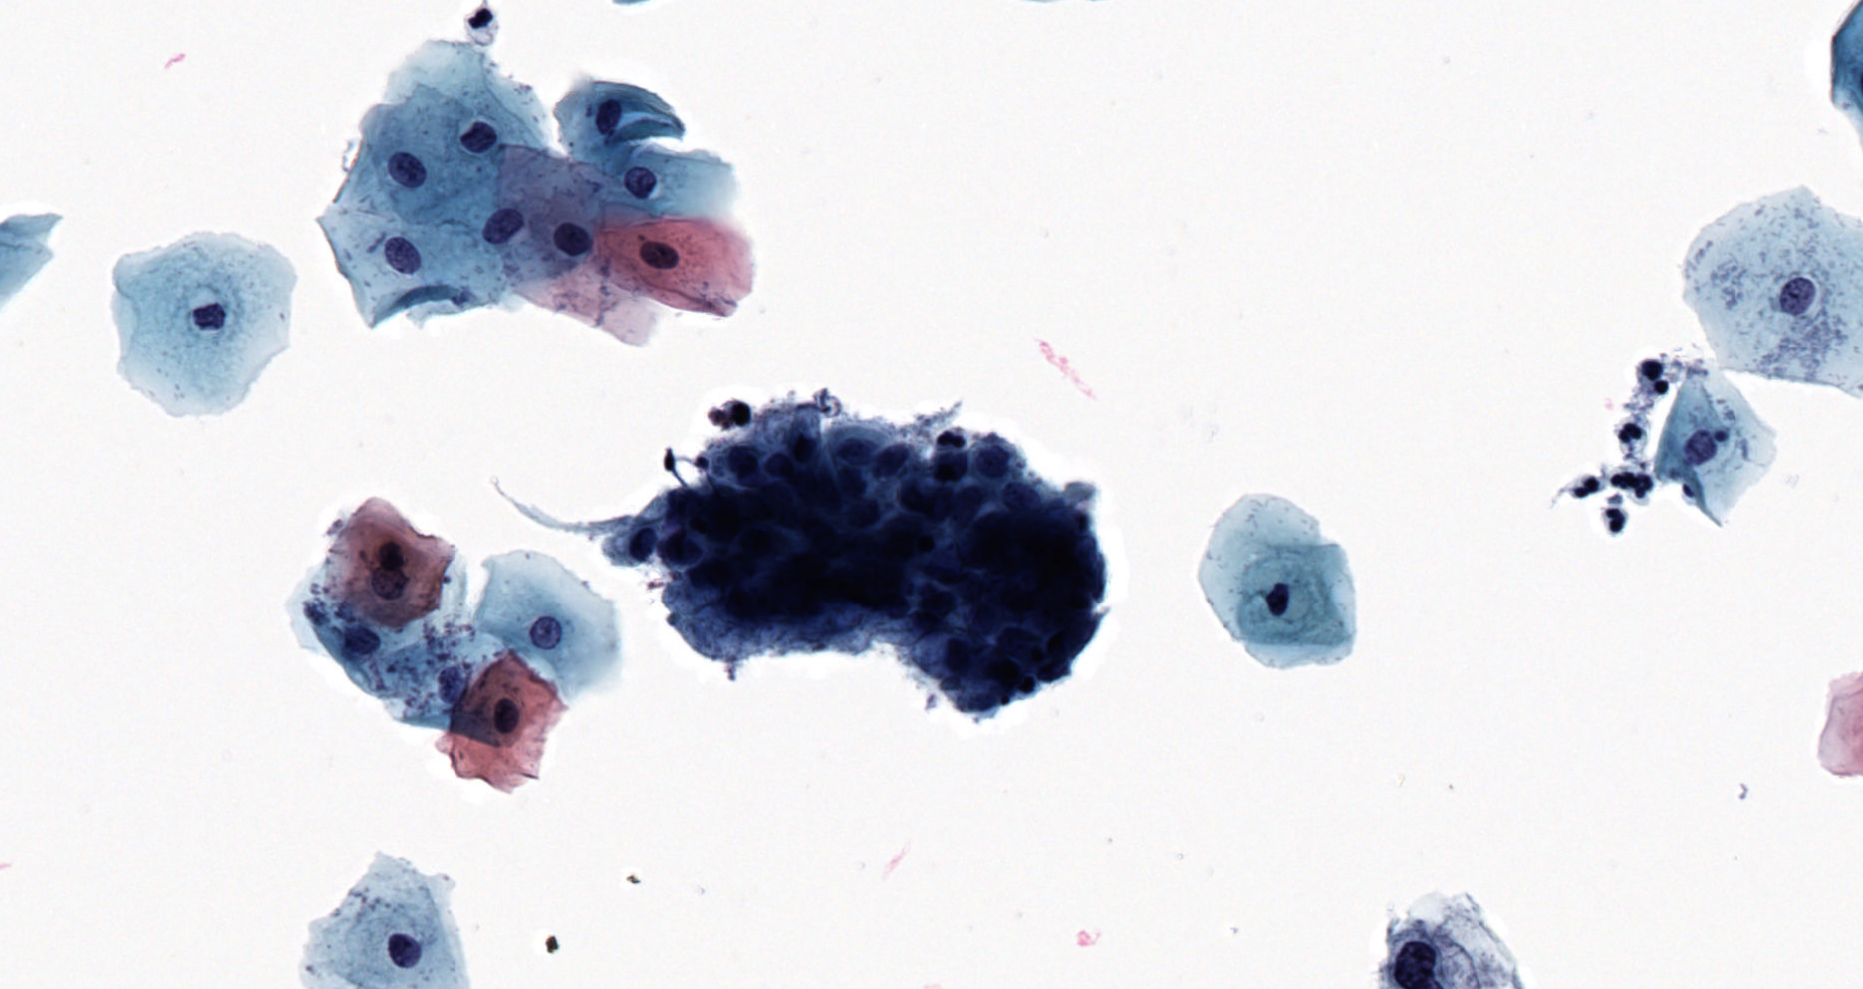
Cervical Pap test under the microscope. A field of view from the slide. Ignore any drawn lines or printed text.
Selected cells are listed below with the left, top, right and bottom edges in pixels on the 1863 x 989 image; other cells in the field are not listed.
- left=64, top=184, right=324, bottom=460: superficial squamous cell(s)
- left=435, top=630, right=565, bottom=801: ASC-US
- left=548, top=371, right=1156, bottom=747: endocervical glandular cell(s)
- left=578, top=192, right=782, bottom=318: ASC-US
- left=1183, top=455, right=1398, bottom=724: superficial squamous cell(s)